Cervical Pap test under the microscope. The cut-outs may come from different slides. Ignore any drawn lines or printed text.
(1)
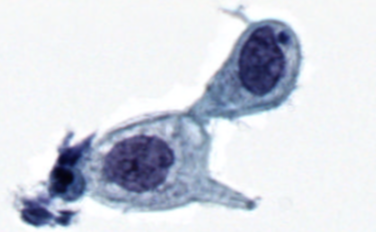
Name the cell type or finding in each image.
The finding here is high-grade squamous intraepithelial lesion (HSIL).
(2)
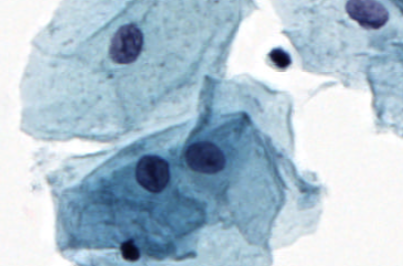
Interpretation: intermediate squamous cell(s).
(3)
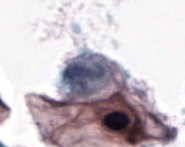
Trichomonas vaginalis.
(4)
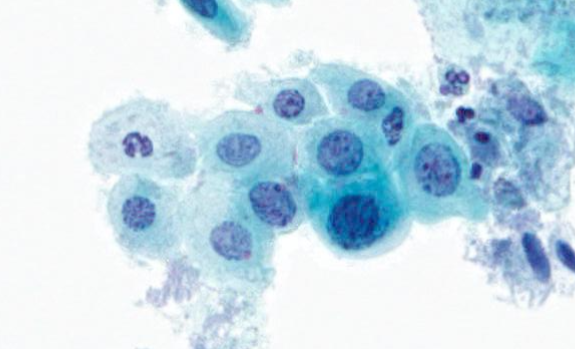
The finding here is squamous metaplasia.
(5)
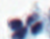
Neutrophil(s).
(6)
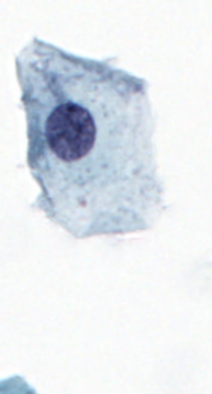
ASC-US.